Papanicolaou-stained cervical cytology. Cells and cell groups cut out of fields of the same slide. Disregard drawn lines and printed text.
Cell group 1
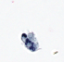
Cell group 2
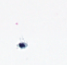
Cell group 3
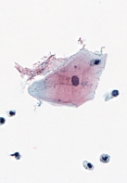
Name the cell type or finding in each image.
Cell group 1: neutrophil(s)
Cell group 2: neutrophil(s)
Cell group 3: keratotic change